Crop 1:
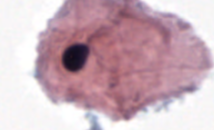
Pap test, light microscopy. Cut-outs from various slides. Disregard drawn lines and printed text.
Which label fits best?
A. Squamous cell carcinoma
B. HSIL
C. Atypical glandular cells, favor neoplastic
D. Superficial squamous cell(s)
D. Superficial squamous cell(s)
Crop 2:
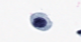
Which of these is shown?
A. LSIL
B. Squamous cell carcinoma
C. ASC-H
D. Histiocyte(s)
C. ASC-H
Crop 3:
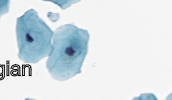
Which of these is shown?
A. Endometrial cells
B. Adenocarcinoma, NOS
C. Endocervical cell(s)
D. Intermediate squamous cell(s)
D. Intermediate squamous cell(s)